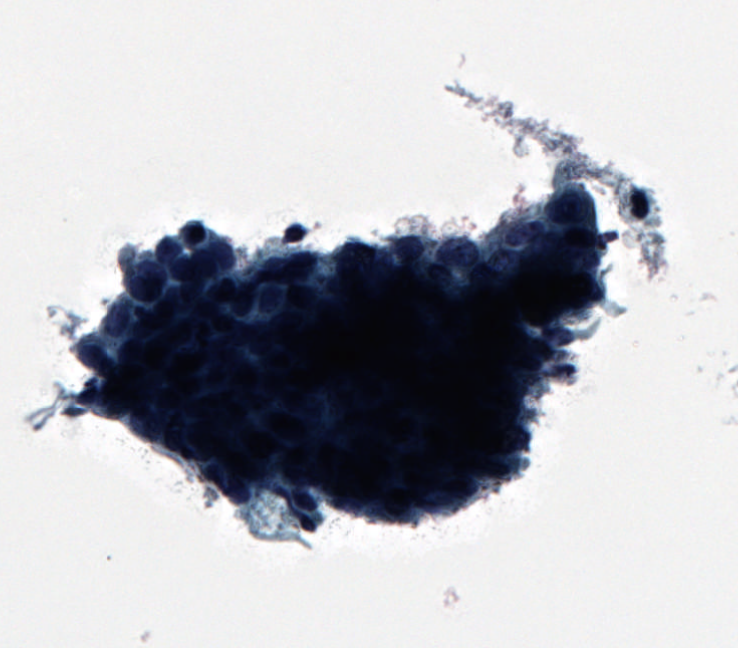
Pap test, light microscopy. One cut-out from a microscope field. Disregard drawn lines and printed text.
This shows atypical glandular cells, NOS.